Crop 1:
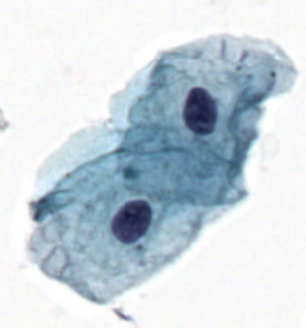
Gynecologic cytology (Pap test).
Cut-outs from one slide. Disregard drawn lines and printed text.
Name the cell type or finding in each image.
Read as intermediate squamous cell(s).
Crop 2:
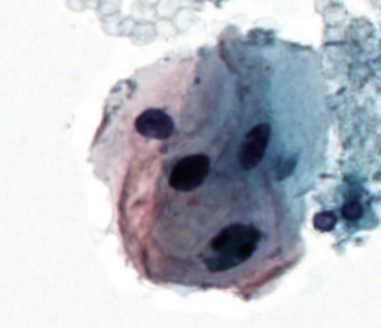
This shows ASC-US.
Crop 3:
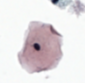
Superficial squamous cell(s). Category: normal cellular component.
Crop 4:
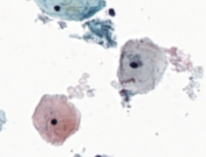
Seen here: superficial squamous cell(s) (category: normal cellular component).
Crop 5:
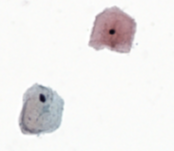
The finding here is superficial squamous cell(s).
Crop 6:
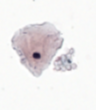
Superficial squamous cell(s).
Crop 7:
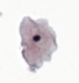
This shows superficial squamous cell(s).
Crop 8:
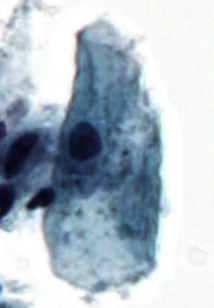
Seen here: ASC-H (category: epithelial cell abnormality, squamous).